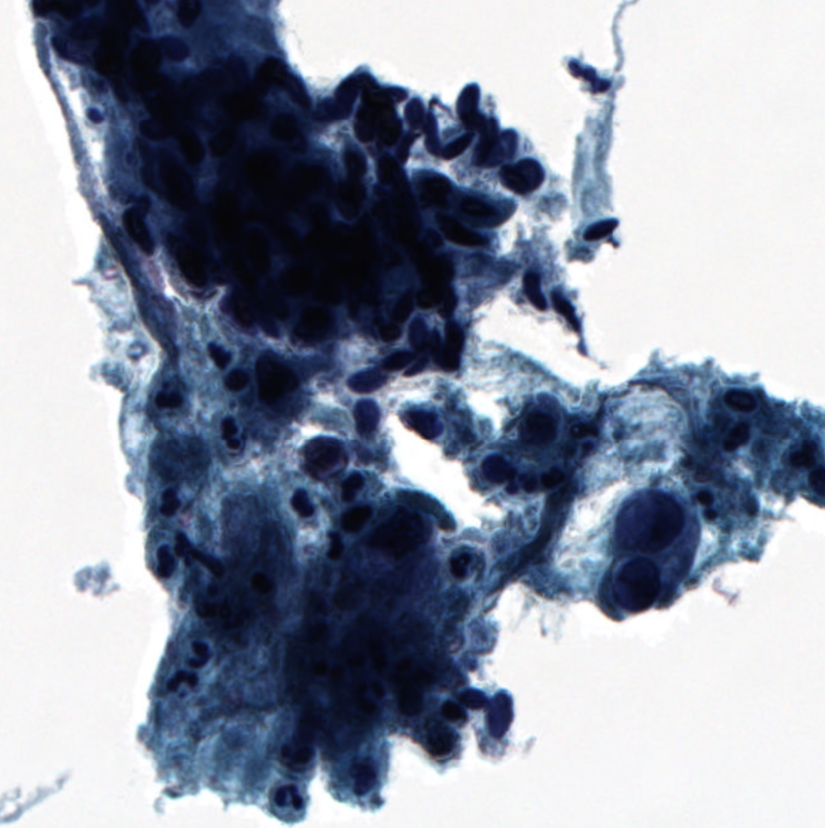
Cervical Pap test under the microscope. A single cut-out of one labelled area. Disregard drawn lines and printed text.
Finding: atypical squamous cells, cannot exclude HSIL (ASC-H)
Category: epithelial cell abnormality, squamous